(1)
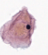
Papanicolaou-stained cervical cytology.
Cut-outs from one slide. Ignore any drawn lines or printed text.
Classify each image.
Seen here: superficial squamous cell(s) (category: normal cellular component).
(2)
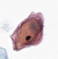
This shows superficial squamous cell(s).
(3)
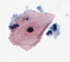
The finding here is superficial squamous cell(s).
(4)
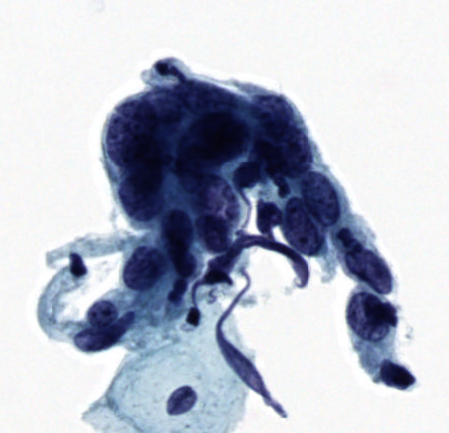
Read as HSIL.
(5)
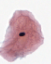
Seen here: superficial squamous cell(s) (category: normal cellular component).